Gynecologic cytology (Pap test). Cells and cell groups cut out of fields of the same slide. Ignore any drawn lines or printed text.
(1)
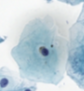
Finding: superficial squamous cell(s)
Category: normal cellular component
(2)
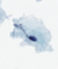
Finding: Candida spp.
Category: organism
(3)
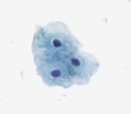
Finding: intermediate squamous cell(s)
Category: normal cellular component
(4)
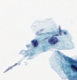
Finding: Candida spp.
Category: organism
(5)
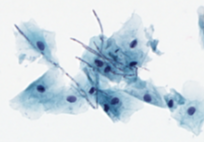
Finding: Candida spp.
Category: organism